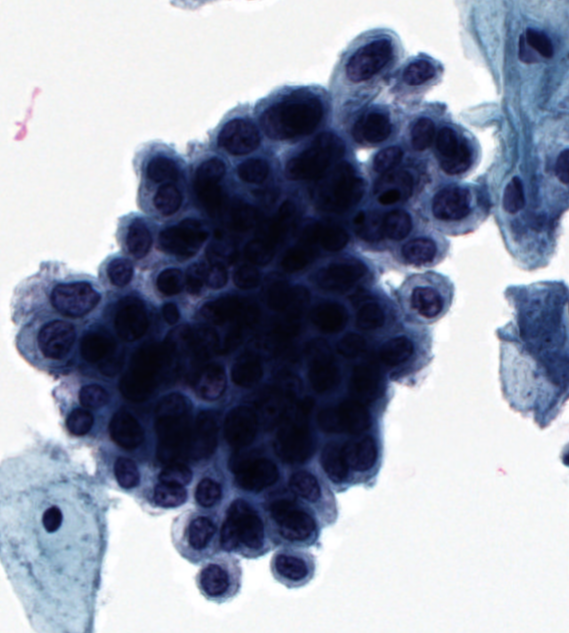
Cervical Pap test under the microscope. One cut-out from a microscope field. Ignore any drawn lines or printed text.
{"finding": "endocervical cell(s)", "category": "normal cellular component"}